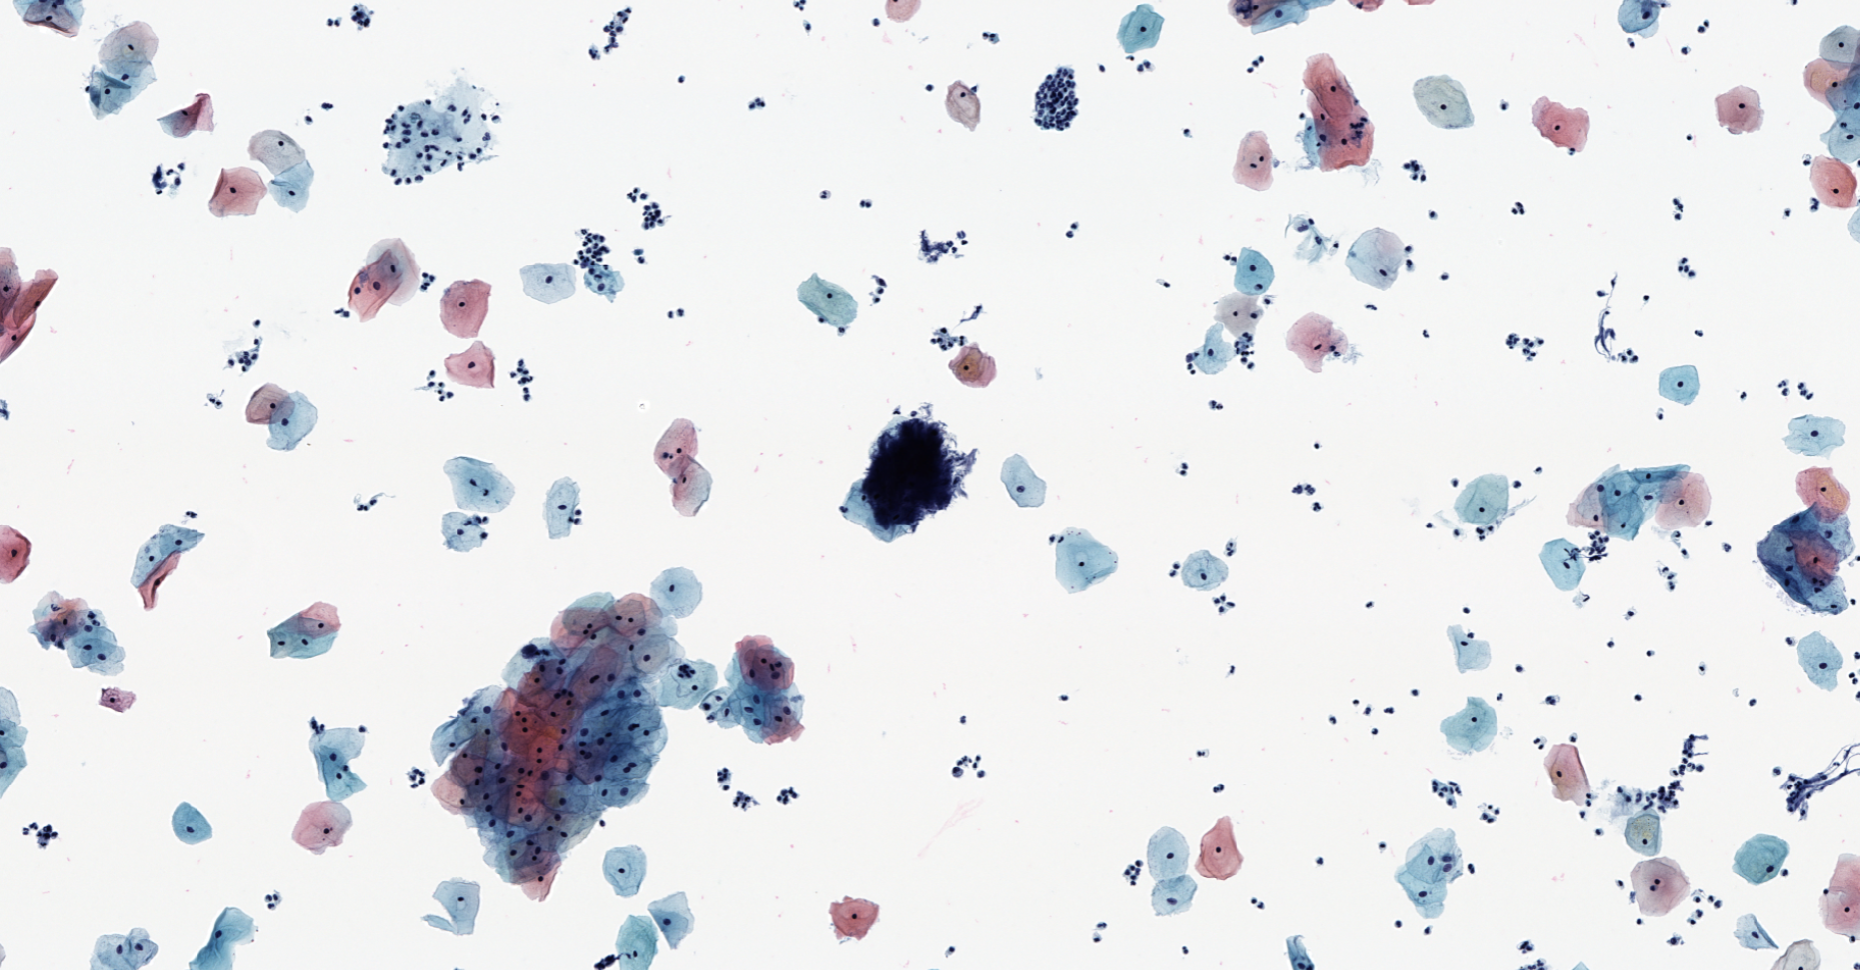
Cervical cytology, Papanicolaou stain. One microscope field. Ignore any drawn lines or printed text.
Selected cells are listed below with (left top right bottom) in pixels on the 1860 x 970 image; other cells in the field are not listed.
- (822 364 1042 587): Actinomyces spp.